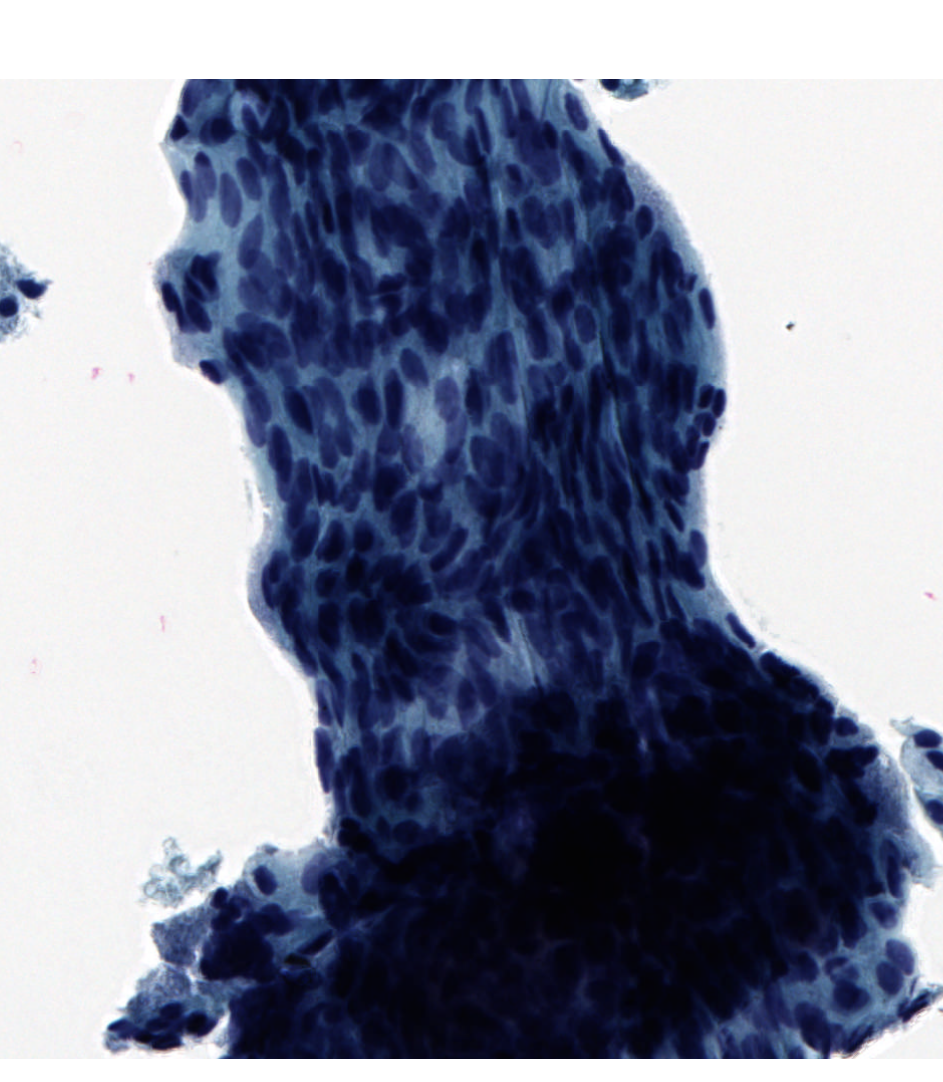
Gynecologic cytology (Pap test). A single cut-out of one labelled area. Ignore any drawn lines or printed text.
Parabasal cell(s). Category: normal cellular component.